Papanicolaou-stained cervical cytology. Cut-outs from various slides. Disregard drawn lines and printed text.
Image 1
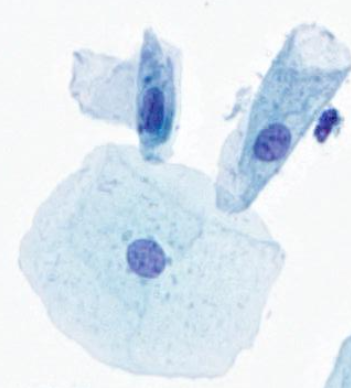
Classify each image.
Seen here: intermediate squamous cell(s) (category: normal cellular component).
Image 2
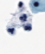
Polymorphonuclear neutrophil(s).
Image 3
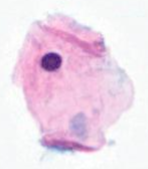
This shows superficial squamous cell(s).
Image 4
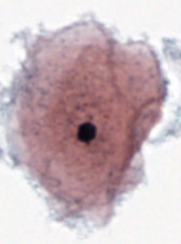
Interpretation: superficial squamous cell(s).